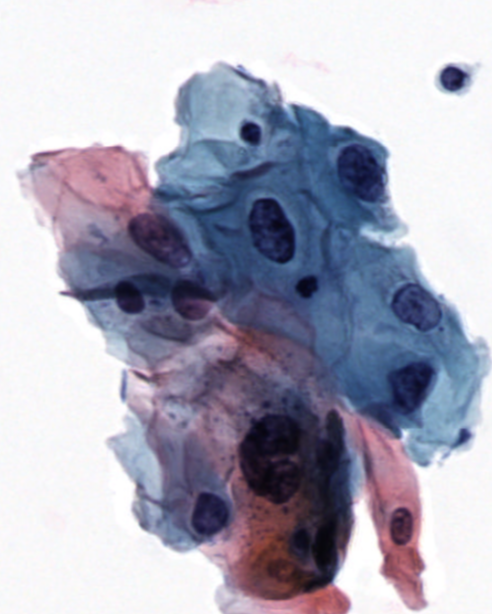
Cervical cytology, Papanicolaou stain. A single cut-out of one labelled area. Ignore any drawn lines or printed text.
Seen here: LSIL (category: epithelial cell abnormality, squamous).